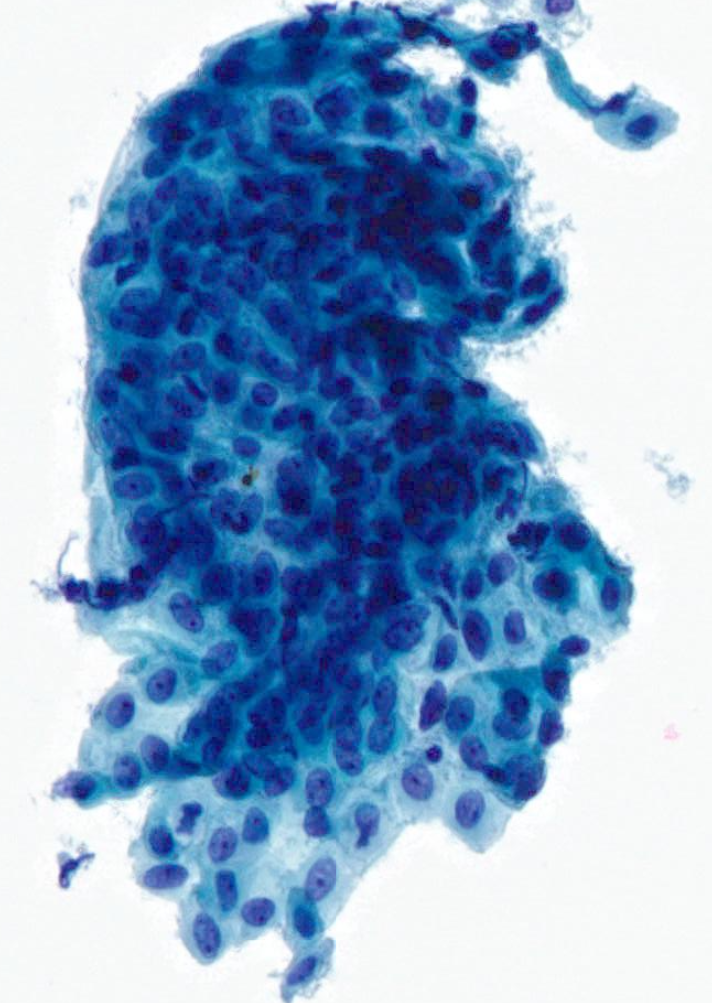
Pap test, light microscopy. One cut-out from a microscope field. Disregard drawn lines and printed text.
Parabasal cell(s).